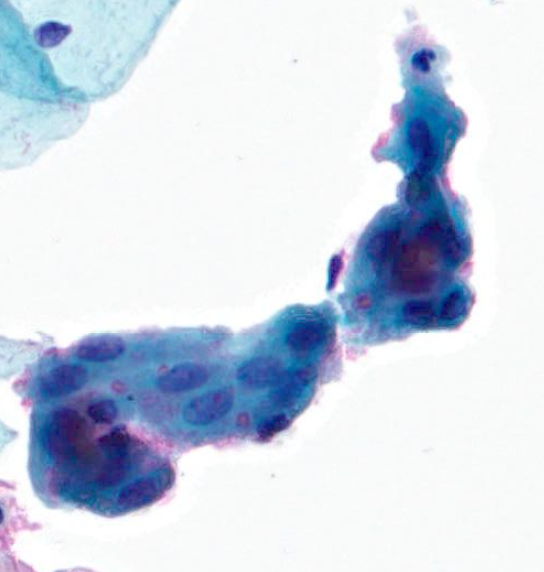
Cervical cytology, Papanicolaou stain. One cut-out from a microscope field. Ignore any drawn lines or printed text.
Squamous metaplasia.